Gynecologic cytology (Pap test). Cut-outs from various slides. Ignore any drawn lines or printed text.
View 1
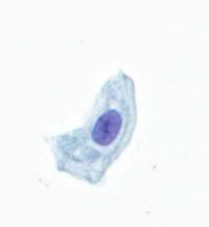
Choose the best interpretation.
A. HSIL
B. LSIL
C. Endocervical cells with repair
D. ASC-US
B. LSIL
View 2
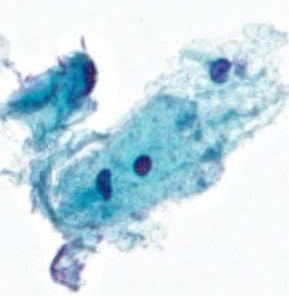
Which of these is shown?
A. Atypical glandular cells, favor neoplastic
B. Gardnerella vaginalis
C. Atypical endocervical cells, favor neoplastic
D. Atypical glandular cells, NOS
B. Gardnerella vaginalis
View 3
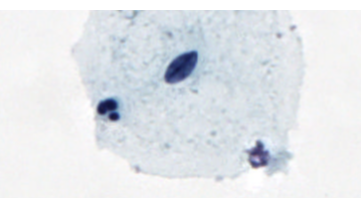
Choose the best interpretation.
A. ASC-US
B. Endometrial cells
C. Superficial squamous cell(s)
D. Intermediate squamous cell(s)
D. Intermediate squamous cell(s)